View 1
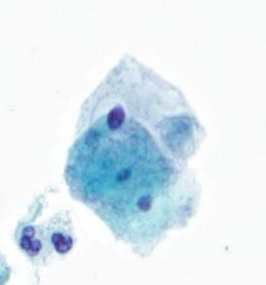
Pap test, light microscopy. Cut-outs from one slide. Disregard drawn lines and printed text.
Finding: Trichomonas vaginalis
Category: organism
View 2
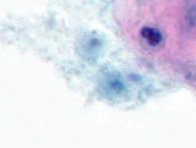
Finding: Trichomonas vaginalis
Category: organism
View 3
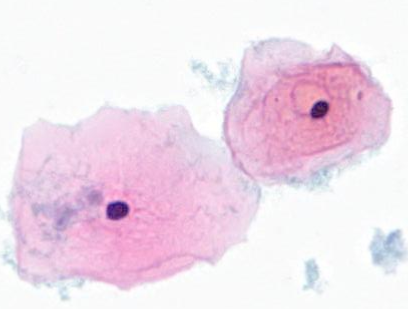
Finding: superficial squamous cell(s)
Category: normal cellular component
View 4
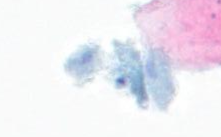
Finding: Trichomonas vaginalis
Category: organism
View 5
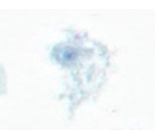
Finding: Trichomonas vaginalis
Category: organism
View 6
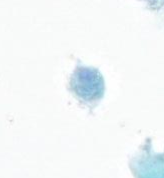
Finding: Trichomonas vaginalis
Category: organism